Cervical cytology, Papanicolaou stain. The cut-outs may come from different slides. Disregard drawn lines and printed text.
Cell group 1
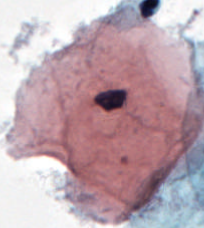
Read as superficial squamous cell(s).
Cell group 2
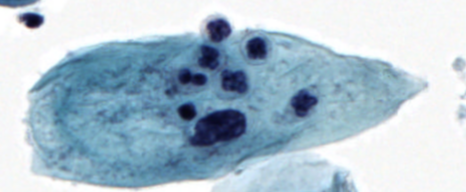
This shows intermediate squamous cell(s).
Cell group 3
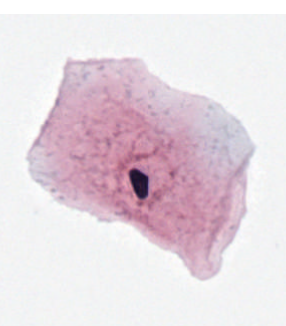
Interpretation: superficial squamous cell(s).